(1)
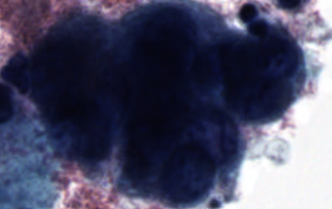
Papanicolaou-stained cervical cytology.
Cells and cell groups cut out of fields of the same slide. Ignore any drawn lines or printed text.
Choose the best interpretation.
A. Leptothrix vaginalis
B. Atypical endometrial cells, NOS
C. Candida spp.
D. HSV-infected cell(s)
D. HSV-infected cell(s)
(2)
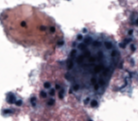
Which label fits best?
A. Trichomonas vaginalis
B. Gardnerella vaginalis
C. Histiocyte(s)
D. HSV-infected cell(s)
B. Gardnerella vaginalis
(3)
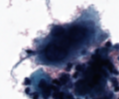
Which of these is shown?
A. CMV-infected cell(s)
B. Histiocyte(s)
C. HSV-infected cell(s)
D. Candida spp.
C. HSV-infected cell(s)